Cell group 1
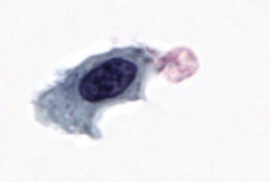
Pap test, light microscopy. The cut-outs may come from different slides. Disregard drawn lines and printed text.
Endocervical cell(s).
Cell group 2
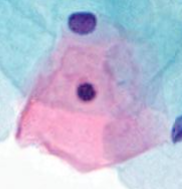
Read as superficial squamous cell(s).
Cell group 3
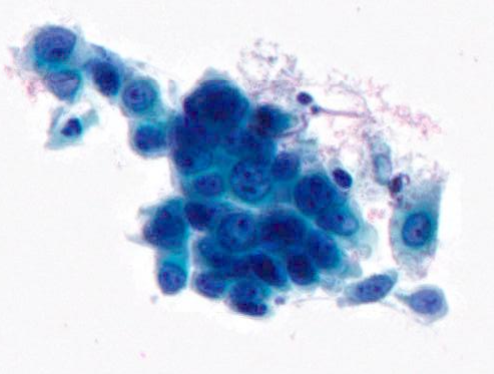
The finding here is high-grade squamous intraepithelial lesion (HSIL).
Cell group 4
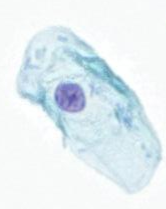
Intermediate squamous cell(s). Category: normal cellular component.
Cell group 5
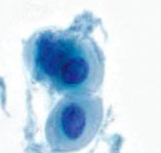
Interpretation: parabasal cell(s).
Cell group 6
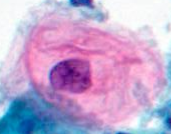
This shows ASC-US.